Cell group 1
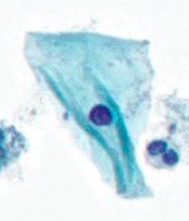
Cervical cytology, Papanicolaou stain.
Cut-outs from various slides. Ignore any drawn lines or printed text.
This shows intermediate squamous cell(s).
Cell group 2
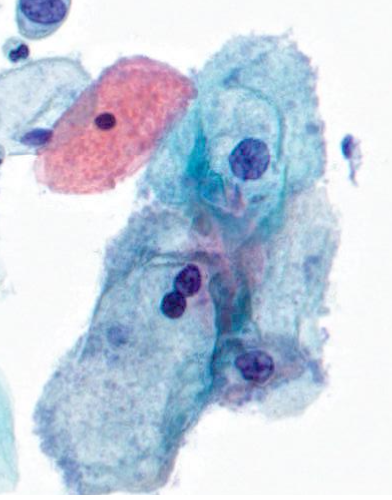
This shows atypical squamous cells of undetermined significance (ASC-US).
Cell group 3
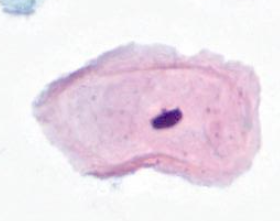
Superficial squamous cell(s). Category: normal cellular component.
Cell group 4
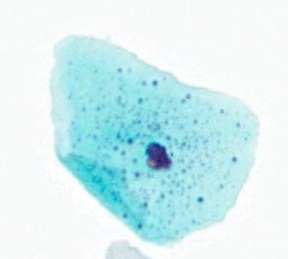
The finding here is superficial squamous cell(s).
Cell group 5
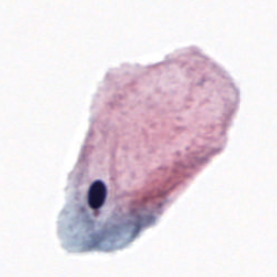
Seen here: superficial squamous cell(s) (category: normal cellular component).